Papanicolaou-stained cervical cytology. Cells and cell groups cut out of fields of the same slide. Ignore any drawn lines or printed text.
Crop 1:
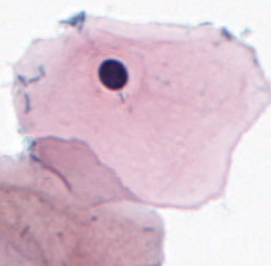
Read as superficial squamous cell(s).
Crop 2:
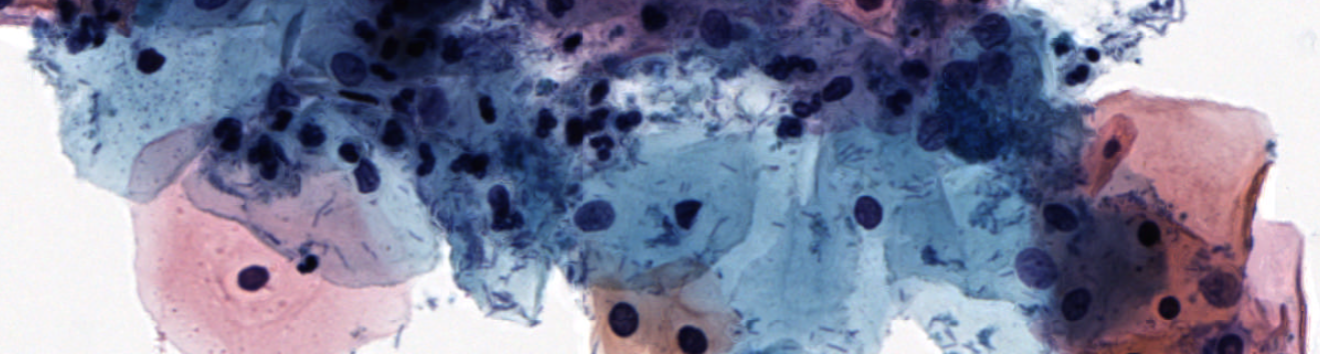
Read as intermediate squamous cell(s).
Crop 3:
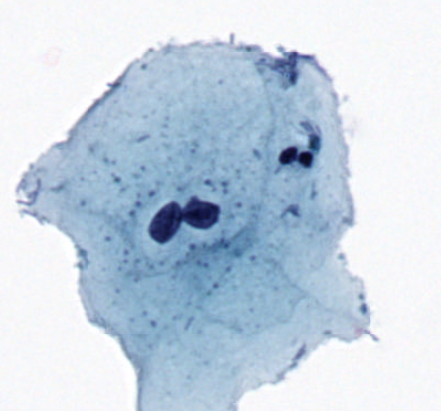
The finding here is intermediate squamous cell(s).
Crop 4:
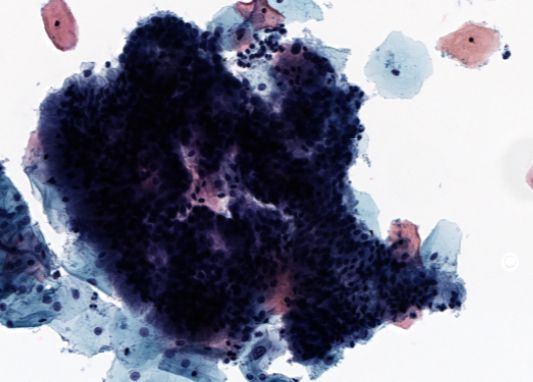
The finding here is endocervical cell(s).
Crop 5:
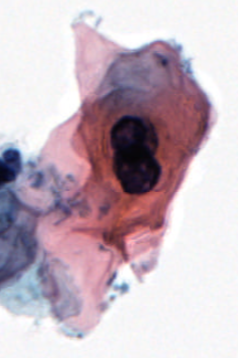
Read as low-grade squamous intraepithelial lesion (LSIL).
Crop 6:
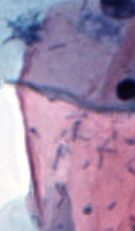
Read as superficial squamous cell(s).